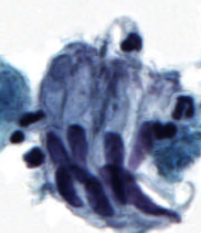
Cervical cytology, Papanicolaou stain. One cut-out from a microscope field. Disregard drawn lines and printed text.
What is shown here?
Endocervical cell(s).